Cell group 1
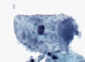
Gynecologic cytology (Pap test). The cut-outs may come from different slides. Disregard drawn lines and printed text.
Finding: Gardnerella vaginalis (shift in flora suggestive of bacterial vaginosis)
Category: organism
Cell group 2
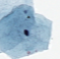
Finding: superficial squamous cell(s)
Category: normal cellular component
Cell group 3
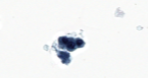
Finding: squamous cell(s) with repair
Category: non-neoplastic finding
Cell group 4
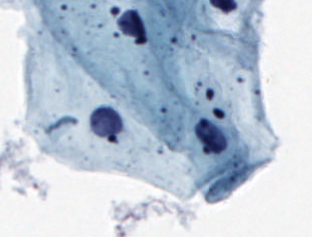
Finding: intermediate squamous cell(s)
Category: normal cellular component
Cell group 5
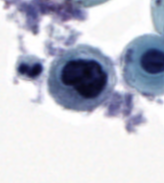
Finding: HSIL
Category: epithelial cell abnormality, squamous